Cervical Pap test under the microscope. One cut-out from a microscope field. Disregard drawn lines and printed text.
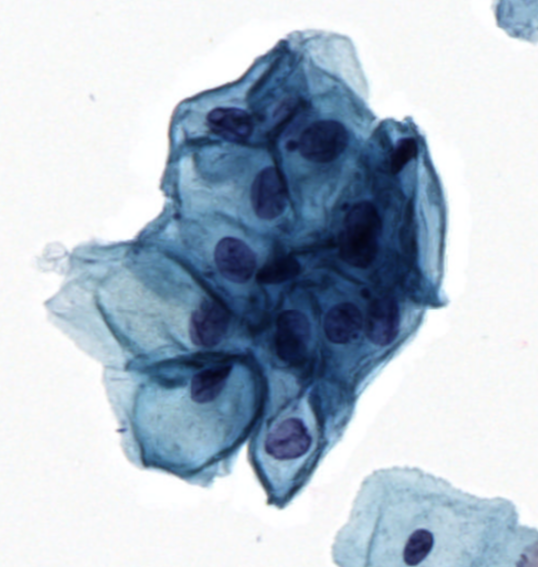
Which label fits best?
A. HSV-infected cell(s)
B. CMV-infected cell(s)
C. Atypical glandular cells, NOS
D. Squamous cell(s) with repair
D. Squamous cell(s) with repair